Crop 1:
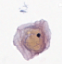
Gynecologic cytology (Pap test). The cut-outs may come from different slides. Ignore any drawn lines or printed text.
{"finding": "superficial squamous cell(s)", "category": "normal cellular component"}
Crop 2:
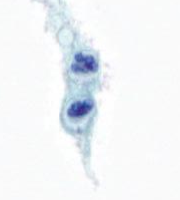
{"finding": "neutrophil(s)"}
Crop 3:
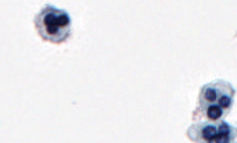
{"finding": "neutrophil(s)"}